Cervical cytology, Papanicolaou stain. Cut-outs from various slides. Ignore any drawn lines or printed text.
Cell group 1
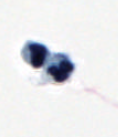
Interpretation: neutrophil(s).
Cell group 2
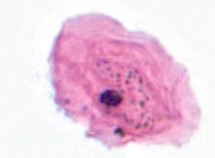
Interpretation: superficial squamous cell(s).
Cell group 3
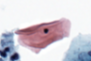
Interpretation: superficial squamous cell(s).
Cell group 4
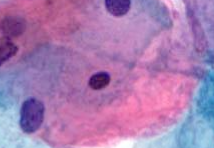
This shows superficial squamous cell(s).